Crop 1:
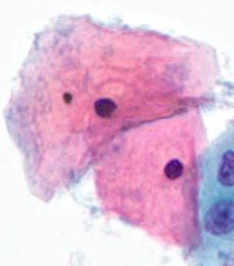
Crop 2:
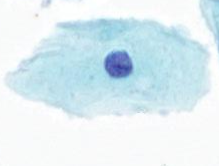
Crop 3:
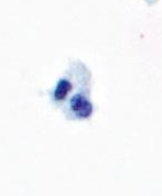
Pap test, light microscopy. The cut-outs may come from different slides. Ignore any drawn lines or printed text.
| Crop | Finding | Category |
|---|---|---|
| 1 | superficial squamous cell(s) | normal cellular component |
| 2 | intermediate squamous cell(s) | normal cellular component |
| 3 | neutrophil(s) | - |